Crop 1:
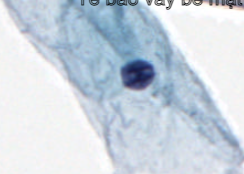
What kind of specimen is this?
Cervical cytology, Papanicolaou stain.
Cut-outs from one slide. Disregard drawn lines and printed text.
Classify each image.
Intermediate squamous cell(s). Category: normal cellular component.
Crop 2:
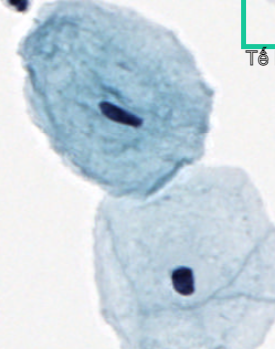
Seen here: superficial squamous cell(s) (category: normal cellular component).
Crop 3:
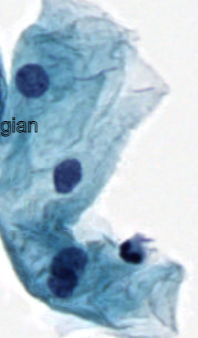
This shows intermediate squamous cell(s).